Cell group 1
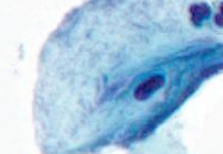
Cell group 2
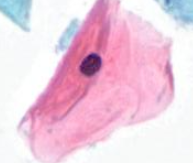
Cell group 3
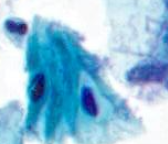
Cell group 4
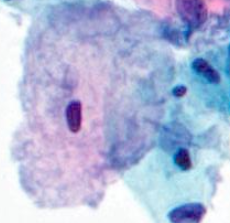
Cervical Pap test under the microscope.
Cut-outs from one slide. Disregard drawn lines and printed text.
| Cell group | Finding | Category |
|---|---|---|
| 1 | superficial squamous cell(s) | normal cellular component |
| 2 | superficial squamous cell(s) | normal cellular component |
| 3 | squamous metaplasia | non-neoplastic finding |
| 4 | Gardnerella vaginalis (shift in flora suggestive of bacterial vaginosis) | organism |